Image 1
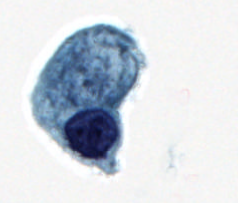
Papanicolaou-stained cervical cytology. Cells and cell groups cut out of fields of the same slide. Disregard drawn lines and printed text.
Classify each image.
Interpretation: squamous metaplasia.
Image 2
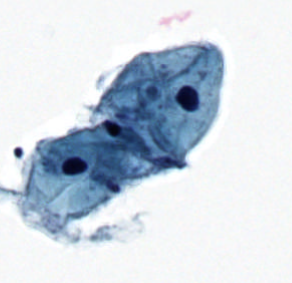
Intermediate squamous cell(s).
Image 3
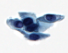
Interpretation: squamous metaplasia.
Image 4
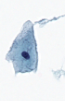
Read as intermediate squamous cell(s).
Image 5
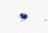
This shows neutrophil(s).